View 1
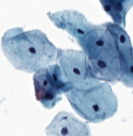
Cervical cytology, Papanicolaou stain.
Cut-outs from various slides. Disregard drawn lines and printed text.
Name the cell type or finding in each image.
Read as intermediate squamous cell(s).
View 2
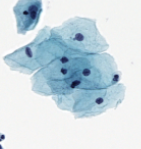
Intermediate squamous cell(s). Category: normal cellular component.
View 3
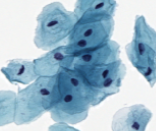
Seen here: intermediate squamous cell(s) (category: normal cellular component).
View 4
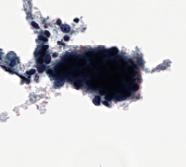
The finding here is high-grade squamous intraepithelial lesion (HSIL).
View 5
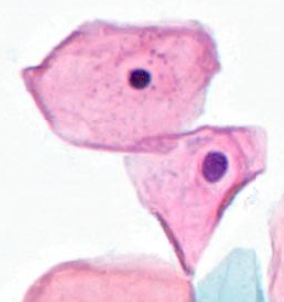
This shows superficial squamous cell(s).